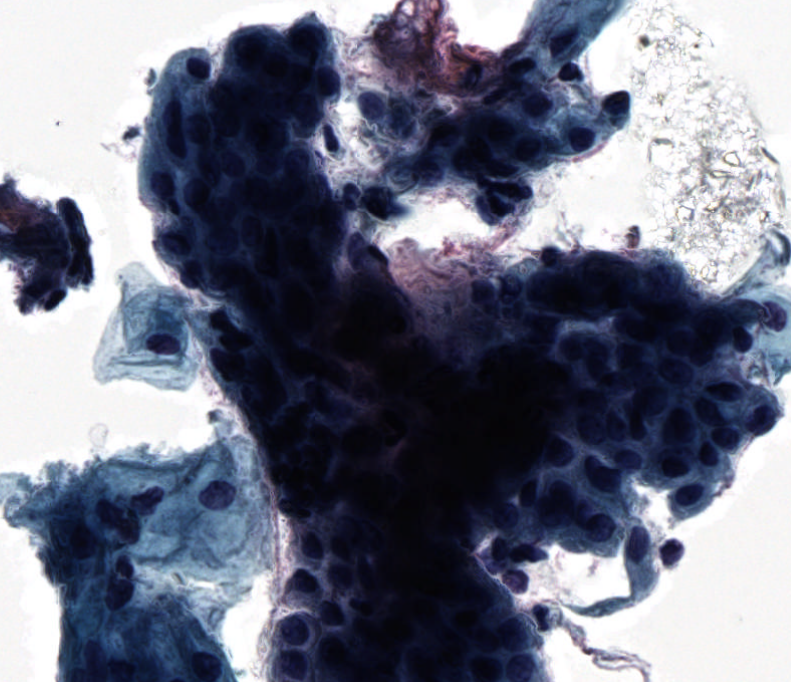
Pap test, light microscopy.
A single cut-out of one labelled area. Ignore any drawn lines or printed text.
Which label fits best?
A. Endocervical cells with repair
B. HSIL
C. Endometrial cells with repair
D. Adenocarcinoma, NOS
B. HSIL